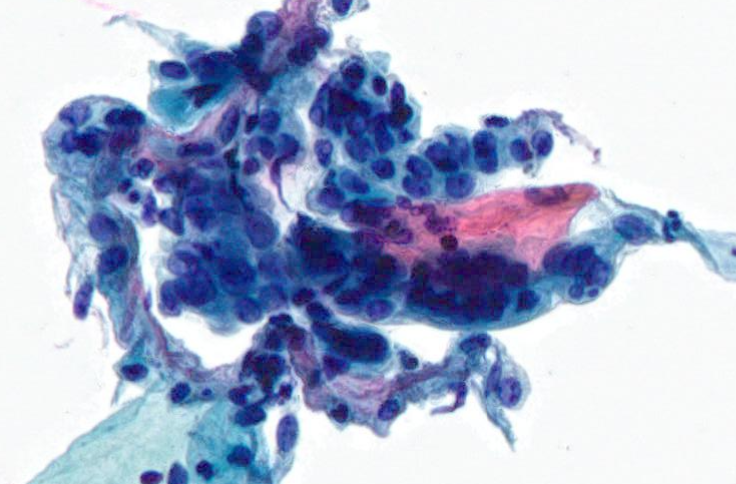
Gynecologic cytology (Pap test).
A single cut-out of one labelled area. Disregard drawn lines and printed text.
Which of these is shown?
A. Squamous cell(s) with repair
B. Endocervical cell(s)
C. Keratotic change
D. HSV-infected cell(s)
B. Endocervical cell(s)